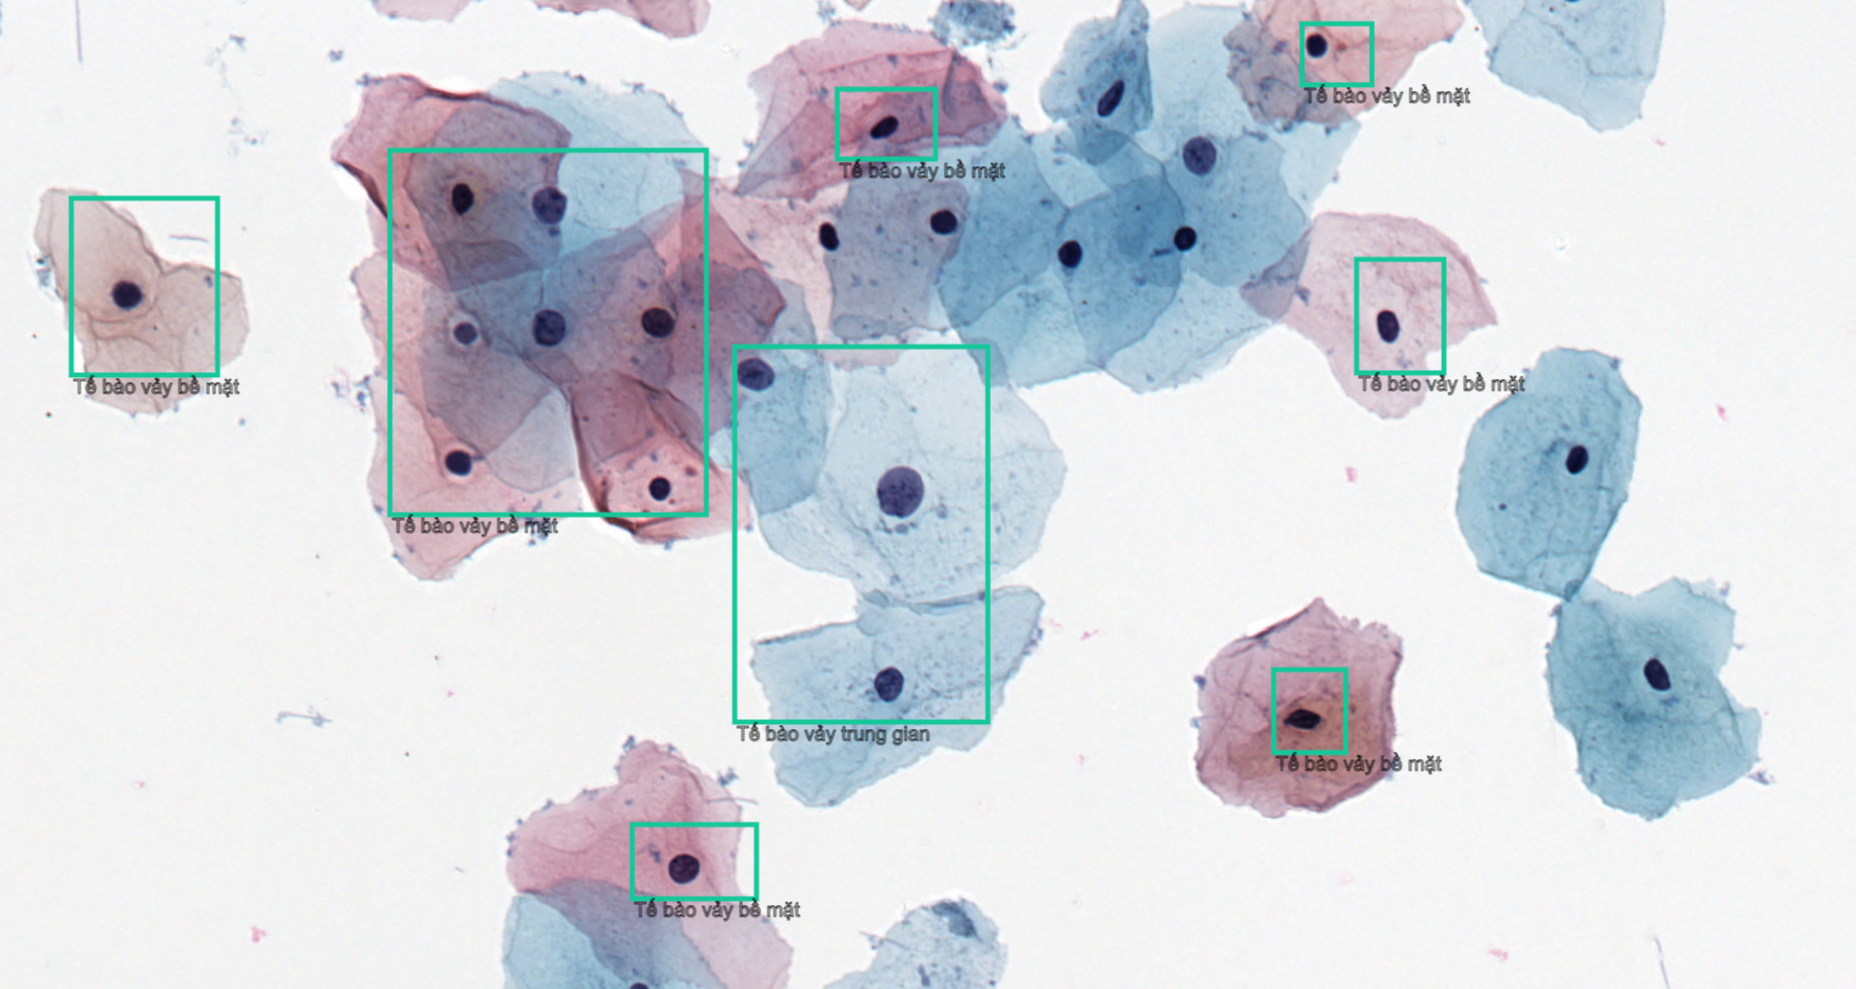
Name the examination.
Pap test, light microscopy.
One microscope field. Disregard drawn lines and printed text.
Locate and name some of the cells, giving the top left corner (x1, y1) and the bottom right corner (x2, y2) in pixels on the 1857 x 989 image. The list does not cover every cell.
1. Superficial squamous cell(s): x1=2, y1=155, x2=198, y2=365
2. Superficial squamous cell(s): x1=290, y1=40, x2=578, y2=282
3. Superficial squamous cell(s): x1=336, y1=325, x2=626, y2=605
4. Superficial squamous cell(s): x1=462, y1=742, x2=801, y2=989
5. Superficial squamous cell(s): x1=681, y1=0, x2=1028, y2=214
6. Intermediate squamous cell(s): x1=716, y1=299, x2=1102, y2=605
7. Superficial squamous cell(s): x1=1023, y1=0, x2=1187, y2=166
8. Superficial squamous cell(s): x1=1176, y1=581, x2=1431, y2=856
9. Superficial squamous cell(s): x1=1453, y1=310, x2=1693, y2=620